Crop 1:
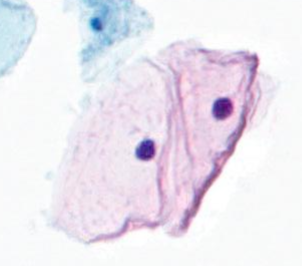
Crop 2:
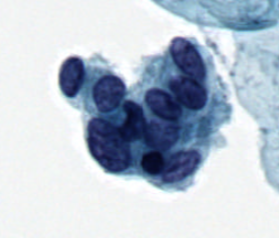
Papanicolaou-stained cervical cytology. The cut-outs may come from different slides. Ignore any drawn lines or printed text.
{"crop_1": "superficial squamous cell(s)", "crop_2": "HSIL"}